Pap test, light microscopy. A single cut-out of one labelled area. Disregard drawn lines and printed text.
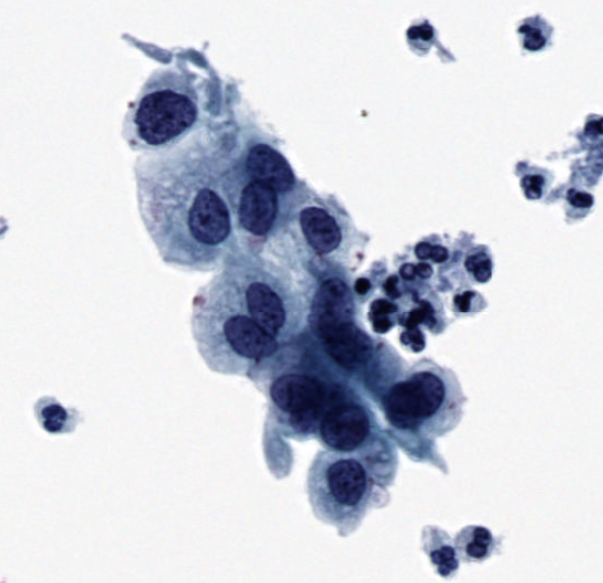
Finding: atypical squamous cells, cannot exclude HSIL (ASC-H)
Category: epithelial cell abnormality, squamous